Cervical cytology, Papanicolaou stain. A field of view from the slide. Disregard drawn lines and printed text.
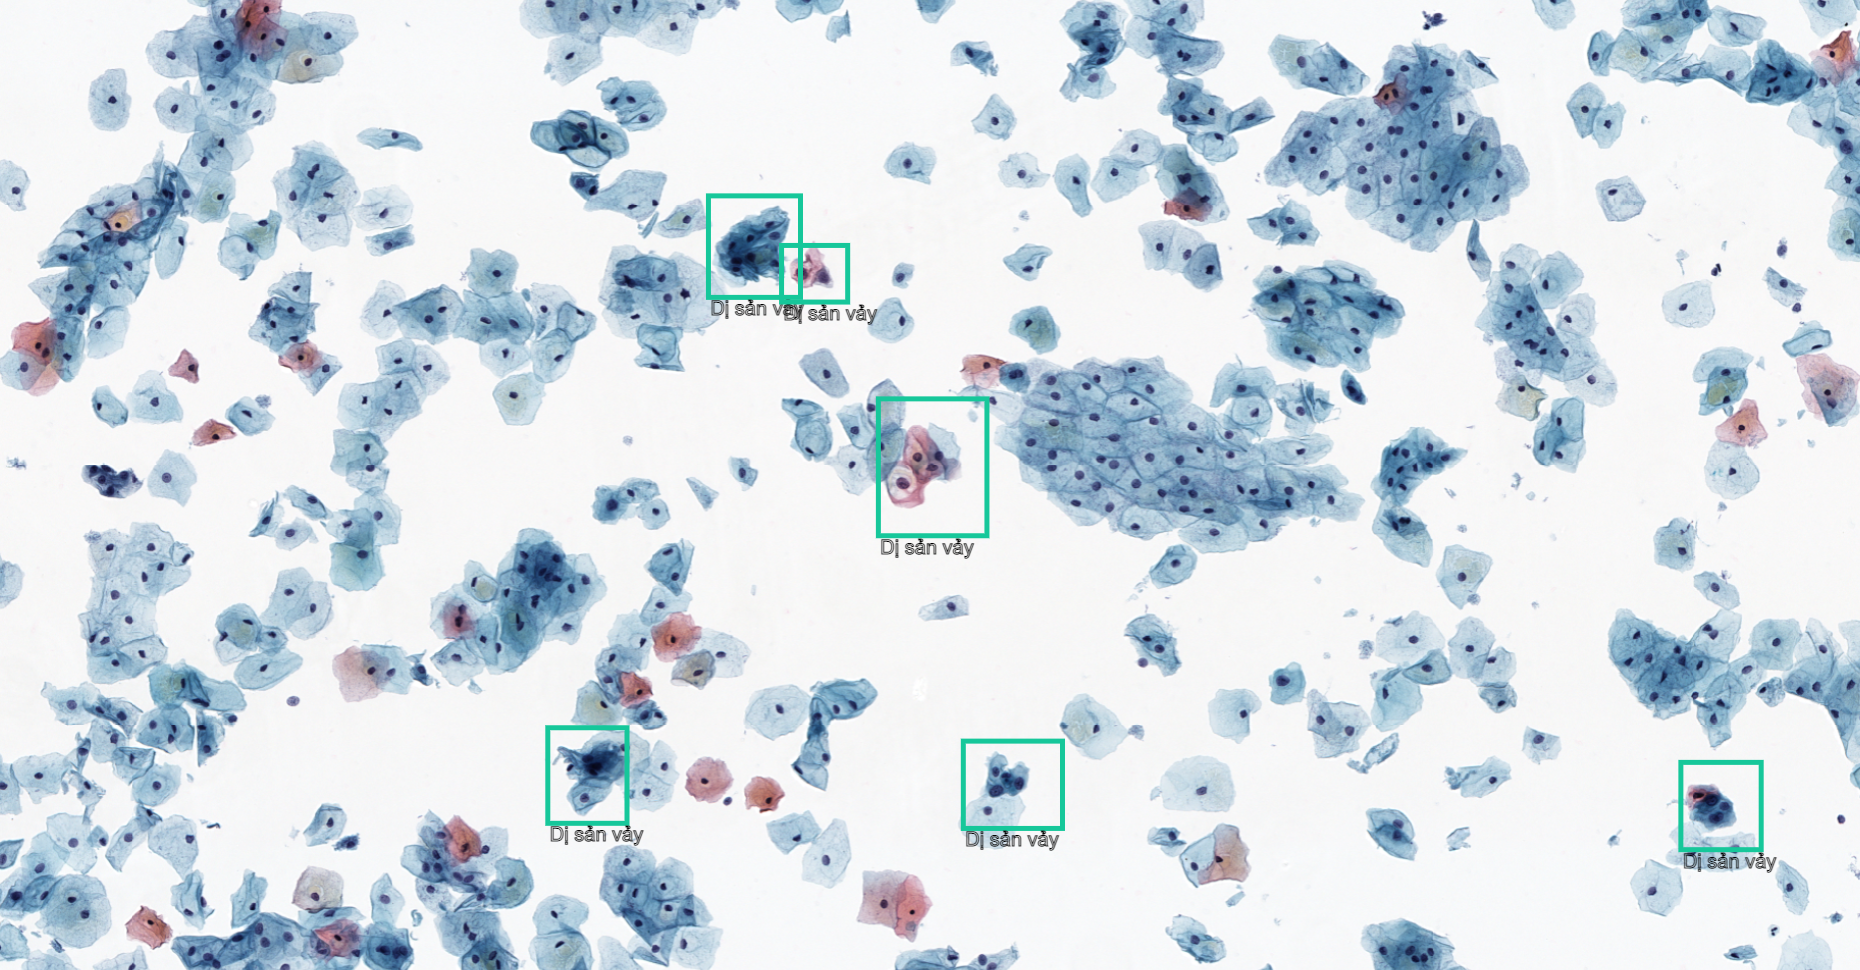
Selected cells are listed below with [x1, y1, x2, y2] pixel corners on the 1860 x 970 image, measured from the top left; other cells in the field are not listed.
LSIL at [878, 399, 987, 536]